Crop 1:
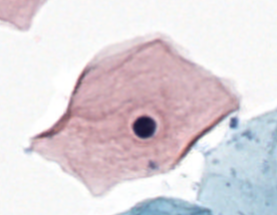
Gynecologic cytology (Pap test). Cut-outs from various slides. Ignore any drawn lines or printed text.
Superficial squamous cell(s).
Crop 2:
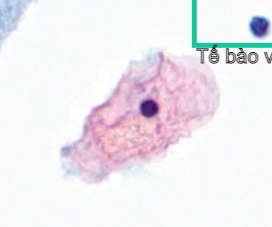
Seen here: superficial squamous cell(s) (category: normal cellular component).
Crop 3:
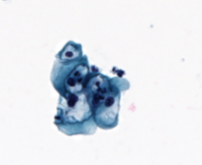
Read as low-grade squamous intraepithelial lesion (LSIL).
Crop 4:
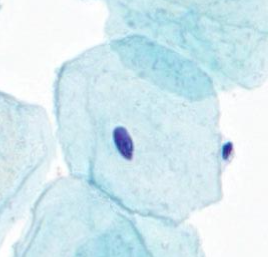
Seen here: intermediate squamous cell(s) (category: normal cellular component).
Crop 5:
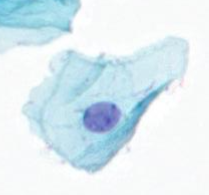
Intermediate squamous cell(s).
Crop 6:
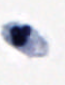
Polymorphonuclear neutrophil(s).
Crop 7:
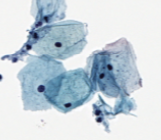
Read as intermediate squamous cell(s).
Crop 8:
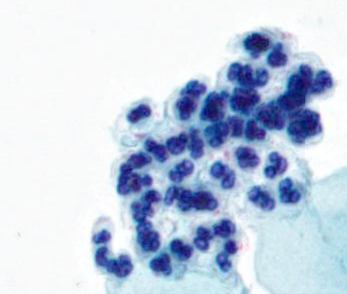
Read as polymorphonuclear neutrophil(s).